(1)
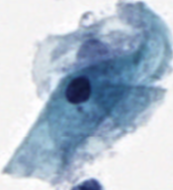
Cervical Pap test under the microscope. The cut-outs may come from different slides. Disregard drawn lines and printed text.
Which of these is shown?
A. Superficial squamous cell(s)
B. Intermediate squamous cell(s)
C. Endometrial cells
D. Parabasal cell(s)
A. Superficial squamous cell(s)
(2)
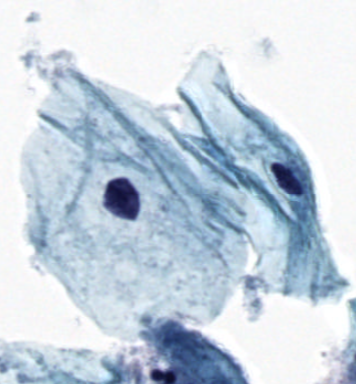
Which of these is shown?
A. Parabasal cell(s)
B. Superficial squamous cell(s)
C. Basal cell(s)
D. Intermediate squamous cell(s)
D. Intermediate squamous cell(s)
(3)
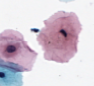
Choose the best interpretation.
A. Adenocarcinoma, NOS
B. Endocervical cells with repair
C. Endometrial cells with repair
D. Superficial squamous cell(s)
D. Superficial squamous cell(s)